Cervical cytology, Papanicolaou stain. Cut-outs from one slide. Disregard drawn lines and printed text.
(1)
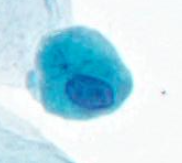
{"finding": "squamous metaplasia", "category": "non-neoplastic finding"}
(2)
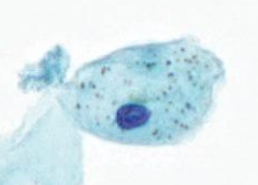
{"finding": "superficial squamous cell(s)", "category": "normal cellular component"}
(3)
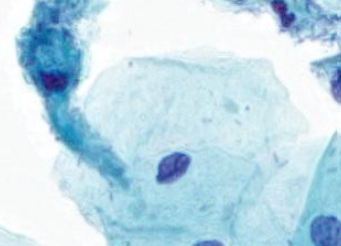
{"finding": "superficial squamous cell(s)", "category": "normal cellular component"}
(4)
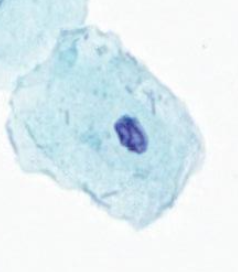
{"finding": "superficial squamous cell(s)", "category": "normal cellular component"}